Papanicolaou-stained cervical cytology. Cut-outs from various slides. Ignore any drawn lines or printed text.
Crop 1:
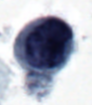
Finding: HSIL
Category: epithelial cell abnormality, squamous
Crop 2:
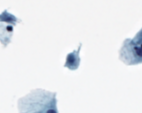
Finding: Trichomonas vaginalis
Category: organism